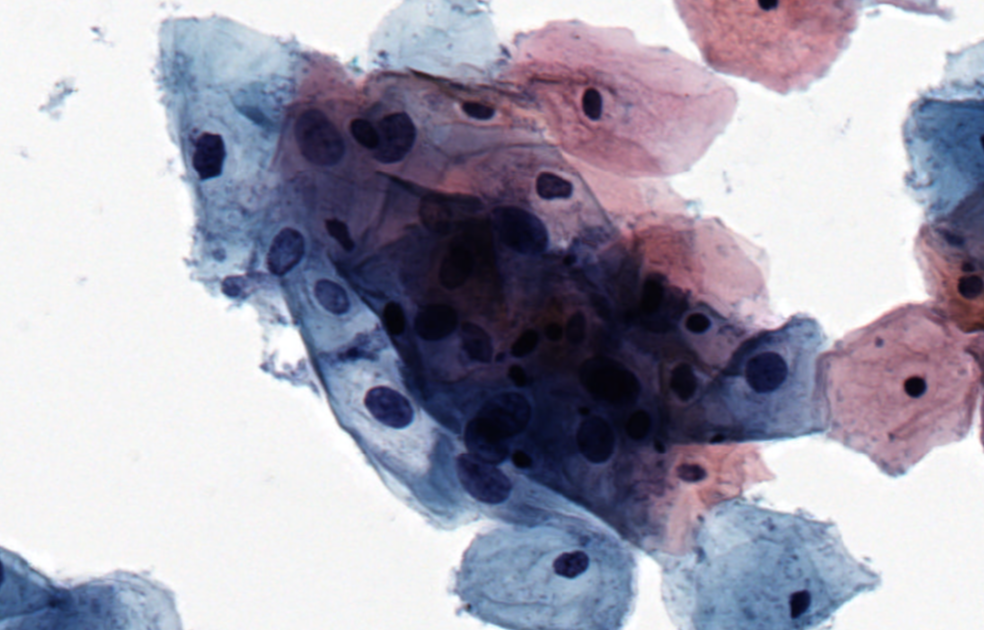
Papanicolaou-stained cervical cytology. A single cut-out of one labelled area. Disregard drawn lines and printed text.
ASC-US.